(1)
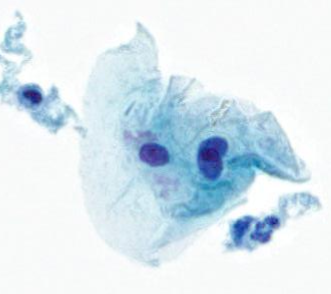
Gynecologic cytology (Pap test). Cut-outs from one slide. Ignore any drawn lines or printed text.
This shows intermediate squamous cell(s).
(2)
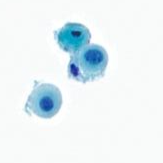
Interpretation: parabasal cell(s).